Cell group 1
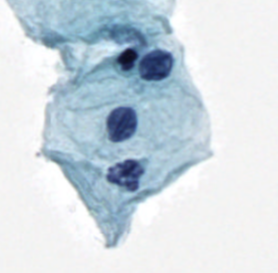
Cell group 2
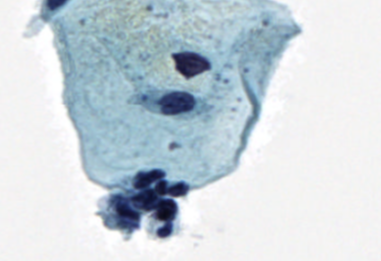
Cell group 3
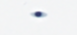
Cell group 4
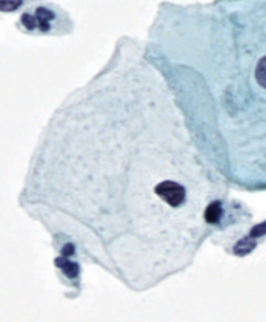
Cervical Pap test under the microscope.
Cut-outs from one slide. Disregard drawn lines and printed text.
Cell group 1: intermediate squamous cell(s)
Cell group 2: superficial squamous cell(s)
Cell group 3: endocervical glandular cell(s)
Cell group 4: superficial squamous cell(s)